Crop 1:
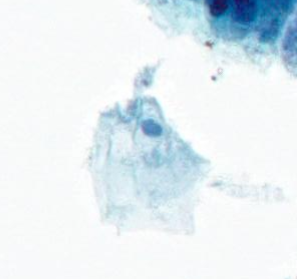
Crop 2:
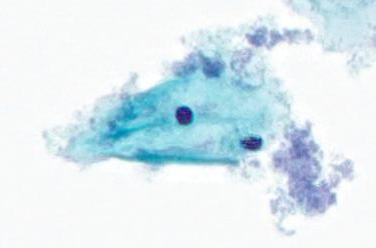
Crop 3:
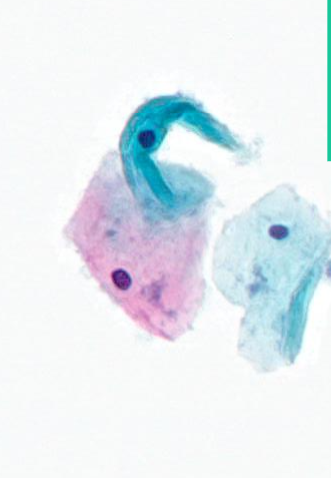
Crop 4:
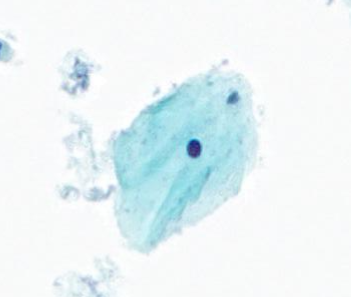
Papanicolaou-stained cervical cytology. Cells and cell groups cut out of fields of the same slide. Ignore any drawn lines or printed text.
Crop 1: superficial squamous cell(s)
Crop 2: superficial squamous cell(s)
Crop 3: superficial squamous cell(s)
Crop 4: superficial squamous cell(s)